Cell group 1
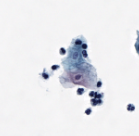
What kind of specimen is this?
Papanicolaou-stained cervical cytology.
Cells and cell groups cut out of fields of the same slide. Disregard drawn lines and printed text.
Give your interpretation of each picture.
Read as squamous cell(s) with a perinuclear halo.
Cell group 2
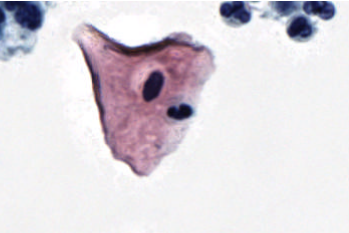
The finding here is squamous cell(s) with a perinuclear halo.
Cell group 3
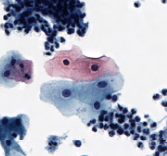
Squamous cell(s) with a perinuclear halo.
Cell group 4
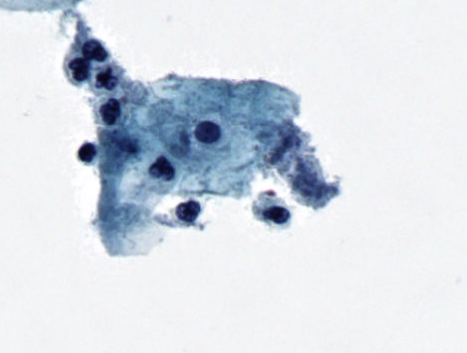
The finding here is intermediate squamous cell(s).
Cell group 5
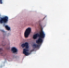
The finding here is squamous cell(s) with a perinuclear halo.